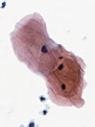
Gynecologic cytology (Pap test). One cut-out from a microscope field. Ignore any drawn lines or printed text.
Read as superficial squamous cell(s).